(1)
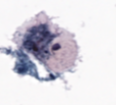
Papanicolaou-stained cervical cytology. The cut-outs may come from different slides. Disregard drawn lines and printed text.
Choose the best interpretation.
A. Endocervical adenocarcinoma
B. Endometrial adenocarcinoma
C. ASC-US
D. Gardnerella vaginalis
D. Gardnerella vaginalis
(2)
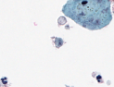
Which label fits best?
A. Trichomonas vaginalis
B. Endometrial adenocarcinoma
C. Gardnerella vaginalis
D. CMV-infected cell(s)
A. Trichomonas vaginalis
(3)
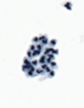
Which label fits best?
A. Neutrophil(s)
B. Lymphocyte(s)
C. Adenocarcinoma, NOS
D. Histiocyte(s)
A. Neutrophil(s)